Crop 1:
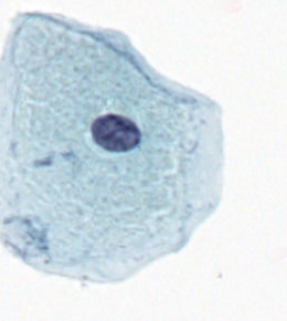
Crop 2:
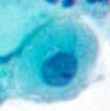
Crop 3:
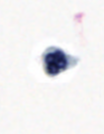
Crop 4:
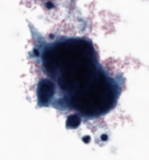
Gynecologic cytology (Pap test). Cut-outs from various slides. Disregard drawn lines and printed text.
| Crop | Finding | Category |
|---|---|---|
| 1 | intermediate squamous cell(s) | normal cellular component |
| 2 | squamous metaplasia | non-neoplastic finding |
| 3 | polymorphonuclear neutrophil(s) | - |
| 4 | cell(s) infected with herpes simplex virus (HSV) | organism |